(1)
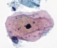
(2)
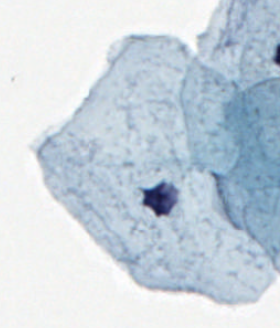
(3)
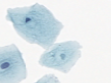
Pap test, light microscopy.
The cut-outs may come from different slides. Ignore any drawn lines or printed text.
Image 1: superficial squamous cell(s)
Image 2: intermediate squamous cell(s)
Image 3: superficial squamous cell(s)